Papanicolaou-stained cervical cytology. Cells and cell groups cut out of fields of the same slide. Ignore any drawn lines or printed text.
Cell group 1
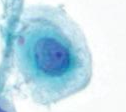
Finding: squamous metaplasia
Category: non-neoplastic finding
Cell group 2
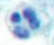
Finding: polymorphonuclear neutrophil(s)
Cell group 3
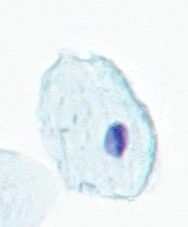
Finding: intermediate squamous cell(s)
Category: normal cellular component
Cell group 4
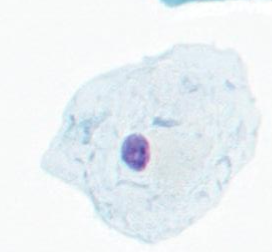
Finding: intermediate squamous cell(s)
Category: normal cellular component
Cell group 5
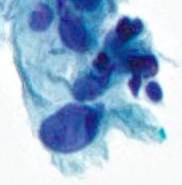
Finding: atypical glandular cells, favor neoplastic
Category: epithelial cell abnormality, glandular
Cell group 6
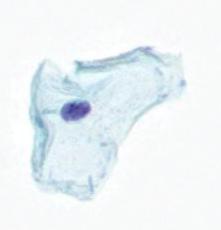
Finding: intermediate squamous cell(s)
Category: normal cellular component
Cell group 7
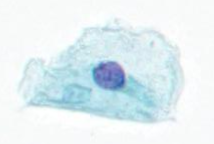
Finding: intermediate squamous cell(s)
Category: normal cellular component
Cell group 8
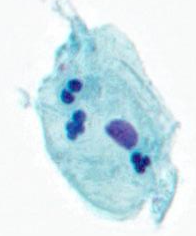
Finding: intermediate squamous cell(s)
Category: normal cellular component